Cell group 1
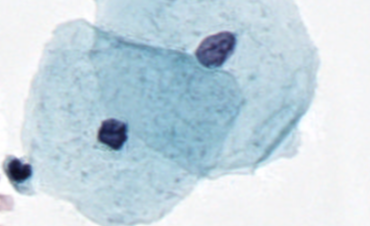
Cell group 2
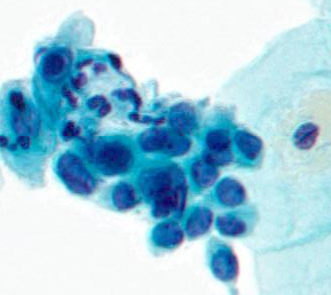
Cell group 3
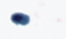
Cervical cytology, Papanicolaou stain.
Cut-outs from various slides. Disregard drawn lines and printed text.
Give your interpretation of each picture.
Cell group 1: intermediate squamous cell(s)
Cell group 2: squamous metaplasia
Cell group 3: squamous metaplasia